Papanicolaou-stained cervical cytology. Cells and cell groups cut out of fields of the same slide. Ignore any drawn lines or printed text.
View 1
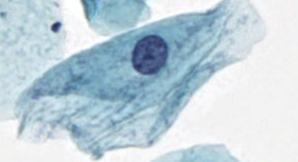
Finding: intermediate squamous cell(s)
Category: normal cellular component
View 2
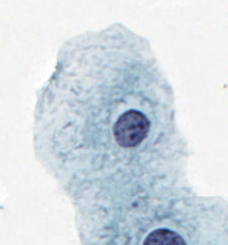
Finding: intermediate squamous cell(s)
Category: normal cellular component
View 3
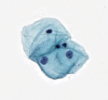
Finding: intermediate squamous cell(s)
Category: normal cellular component
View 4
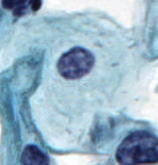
Finding: intermediate squamous cell(s)
Category: normal cellular component
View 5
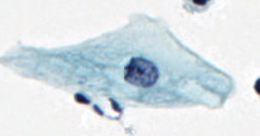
Finding: intermediate squamous cell(s)
Category: normal cellular component